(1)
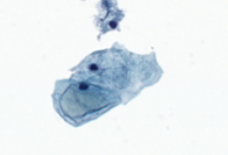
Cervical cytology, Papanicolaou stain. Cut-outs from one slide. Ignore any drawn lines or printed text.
Seen here: superficial squamous cell(s) (category: normal cellular component).
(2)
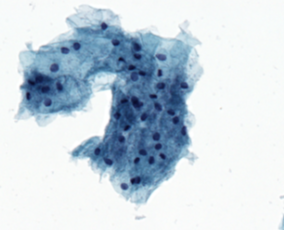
Shift in flora suggestive of bacterial vaginosis.